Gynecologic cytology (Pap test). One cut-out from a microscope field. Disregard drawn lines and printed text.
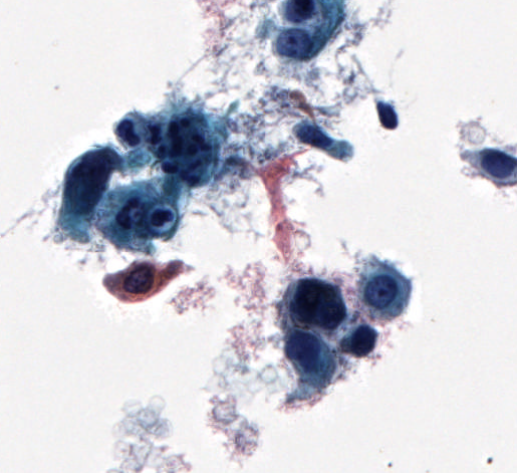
{"finding": "squamous cell carcinoma", "category": "epithelial cell abnormality, squamous"}